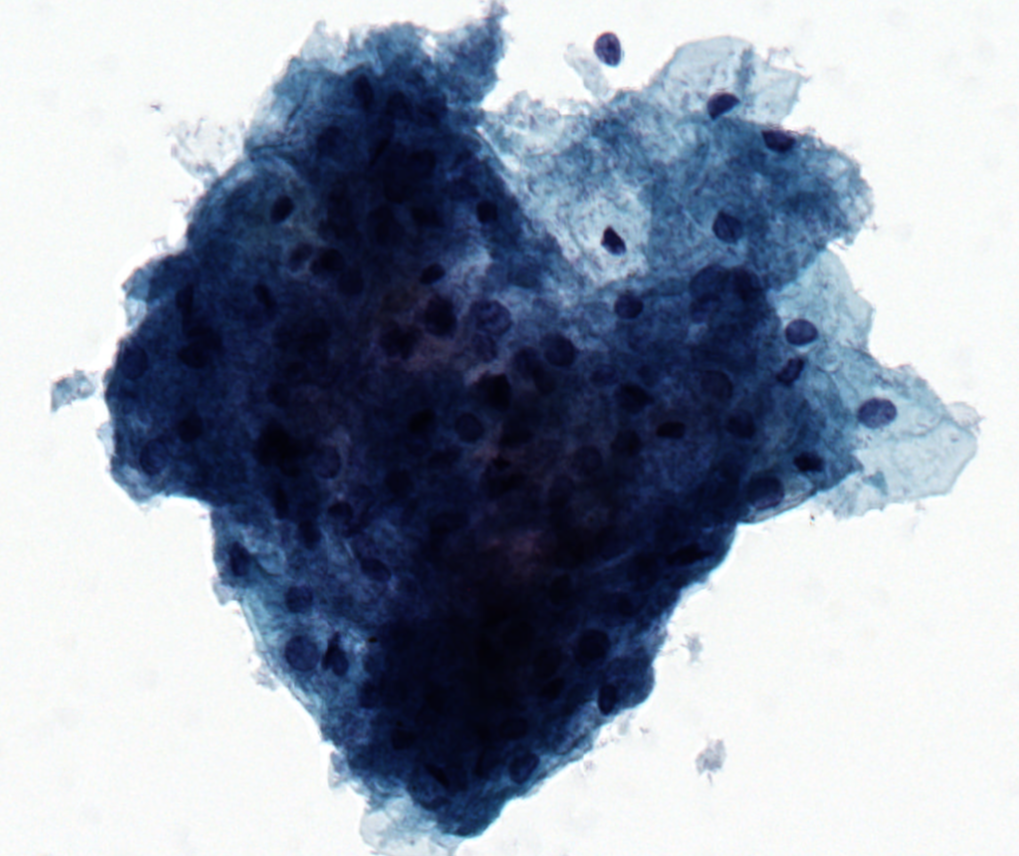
Cervical Pap test under the microscope.
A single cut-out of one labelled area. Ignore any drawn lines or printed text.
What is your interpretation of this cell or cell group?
This shows Gardnerella vaginalis.